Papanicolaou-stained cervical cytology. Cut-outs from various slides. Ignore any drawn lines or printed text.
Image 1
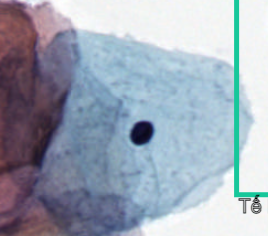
Finding: intermediate squamous cell(s)
Category: normal cellular component
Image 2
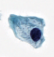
Finding: LSIL
Category: epithelial cell abnormality, squamous